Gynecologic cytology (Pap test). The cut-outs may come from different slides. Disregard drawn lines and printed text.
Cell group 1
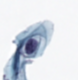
Finding: ASC-US
Category: epithelial cell abnormality, squamous
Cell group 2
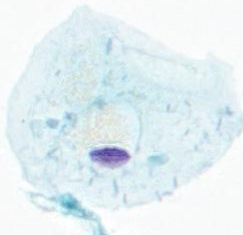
Finding: superficial squamous cell(s)
Category: normal cellular component
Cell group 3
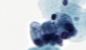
Finding: endocervical glandular cell(s)
Category: normal cellular component
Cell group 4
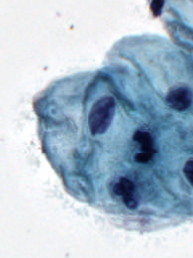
Finding: intermediate squamous cell(s)
Category: normal cellular component